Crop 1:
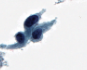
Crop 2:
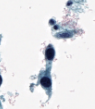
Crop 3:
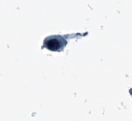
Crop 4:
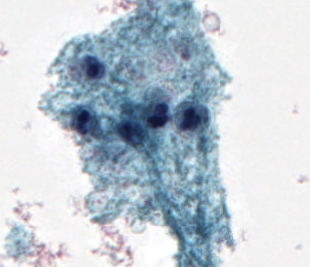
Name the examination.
Papanicolaou-stained cervical cytology.
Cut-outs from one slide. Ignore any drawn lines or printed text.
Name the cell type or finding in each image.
Crop 1: high-grade squamous intraepithelial lesion (HSIL)
Crop 2: LSIL
Crop 3: ASC-H
Crop 4: superficial squamous cell(s)